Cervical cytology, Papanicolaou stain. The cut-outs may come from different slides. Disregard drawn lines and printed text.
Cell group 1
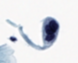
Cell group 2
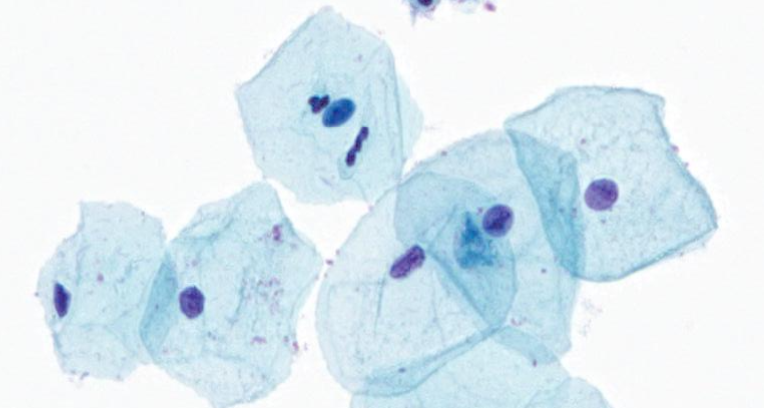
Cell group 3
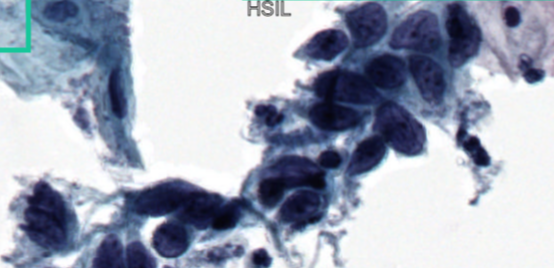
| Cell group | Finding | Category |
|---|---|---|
| 1 | ASC-H | epithelial cell abnormality, squamous |
| 2 | intermediate squamous cell(s) | normal cellular component |
| 3 | endocervical glandular cell(s) | normal cellular component |